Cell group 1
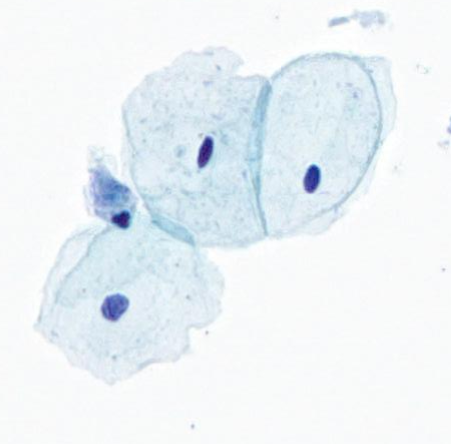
Cervical Pap test under the microscope.
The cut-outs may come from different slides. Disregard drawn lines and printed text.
Read as superficial squamous cell(s).
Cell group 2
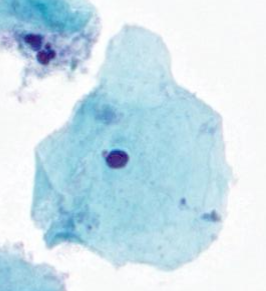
Interpretation: superficial squamous cell(s).
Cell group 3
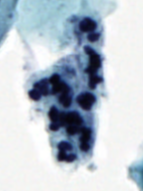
Polymorphonuclear neutrophil(s).
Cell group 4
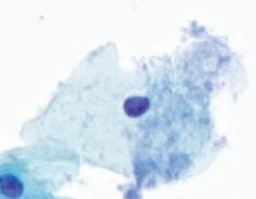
Interpretation: Gardnerella vaginalis (shift in flora suggestive of bacterial vaginosis).